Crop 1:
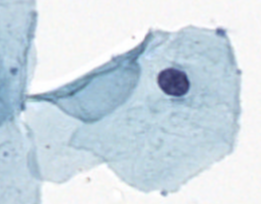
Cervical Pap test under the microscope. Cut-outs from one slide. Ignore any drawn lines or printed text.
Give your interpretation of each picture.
Interpretation: intermediate squamous cell(s).
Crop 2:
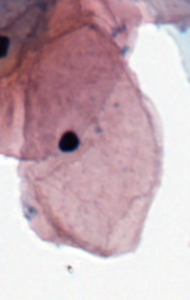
Superficial squamous cell(s).